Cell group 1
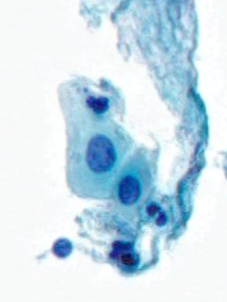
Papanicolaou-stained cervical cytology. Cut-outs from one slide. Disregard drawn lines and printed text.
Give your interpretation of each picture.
Read as squamous metaplasia.
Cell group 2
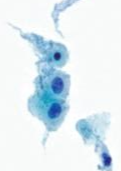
The finding here is squamous metaplasia.
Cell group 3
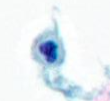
Read as neutrophil(s).
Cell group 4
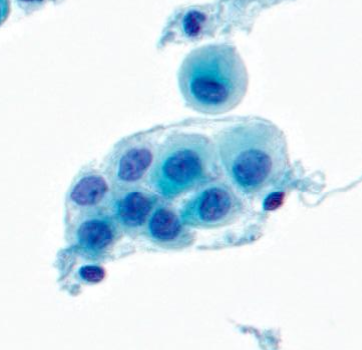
Read as parabasal cell(s).
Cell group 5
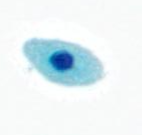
Squamous metaplasia.